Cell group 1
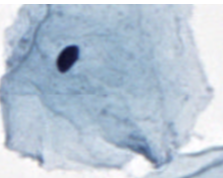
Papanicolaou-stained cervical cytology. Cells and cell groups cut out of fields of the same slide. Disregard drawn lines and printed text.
The finding here is superficial squamous cell(s).
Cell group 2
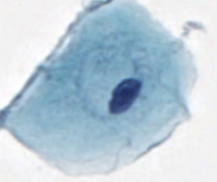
The finding here is intermediate squamous cell(s).
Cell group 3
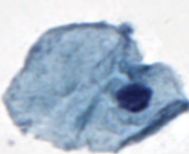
Interpretation: intermediate squamous cell(s).
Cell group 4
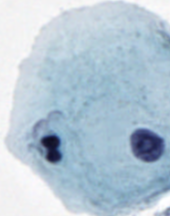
Interpretation: intermediate squamous cell(s).
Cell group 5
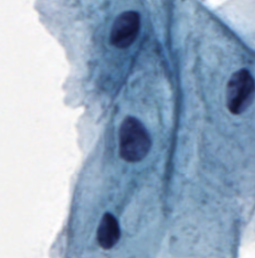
Read as intermediate squamous cell(s).
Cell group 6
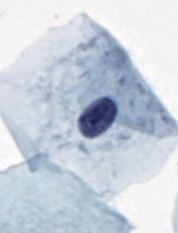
This shows intermediate squamous cell(s).
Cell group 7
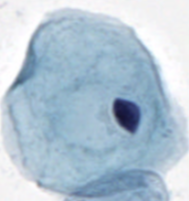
Superficial squamous cell(s).
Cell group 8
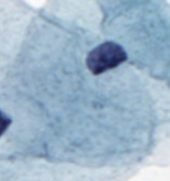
Intermediate squamous cell(s).